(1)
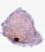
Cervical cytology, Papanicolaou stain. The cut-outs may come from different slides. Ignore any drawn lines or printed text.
This shows superficial squamous cell(s).
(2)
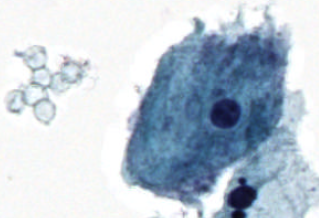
Intermediate squamous cell(s).
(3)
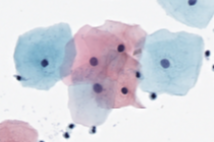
Intermediate squamous cell(s). Category: normal cellular component.
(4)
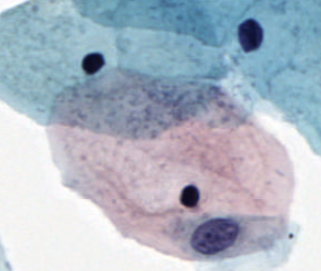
Interpretation: superficial squamous cell(s).
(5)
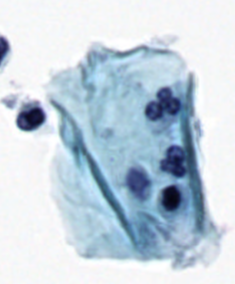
Superficial squamous cell(s).
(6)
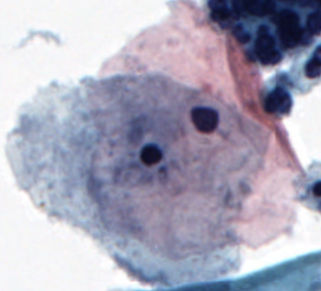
Superficial squamous cell(s). Category: normal cellular component.
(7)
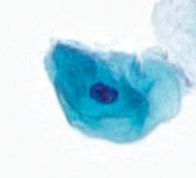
Intermediate squamous cell(s).
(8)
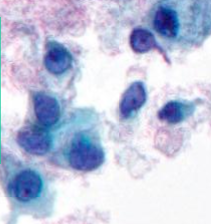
The finding here is high-grade squamous intraepithelial lesion (HSIL).